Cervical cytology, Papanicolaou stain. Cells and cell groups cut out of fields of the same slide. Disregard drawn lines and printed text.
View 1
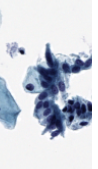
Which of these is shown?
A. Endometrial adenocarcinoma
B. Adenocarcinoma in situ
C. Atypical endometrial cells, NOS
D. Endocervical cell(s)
D. Endocervical cell(s)
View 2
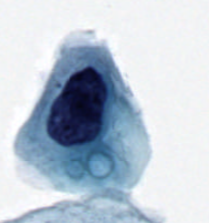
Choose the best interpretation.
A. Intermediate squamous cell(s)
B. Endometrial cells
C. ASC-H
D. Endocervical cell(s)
C. ASC-H
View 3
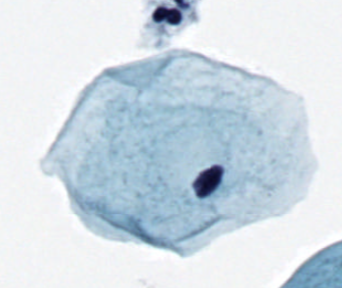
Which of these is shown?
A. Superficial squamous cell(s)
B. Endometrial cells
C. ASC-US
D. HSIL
A. Superficial squamous cell(s)